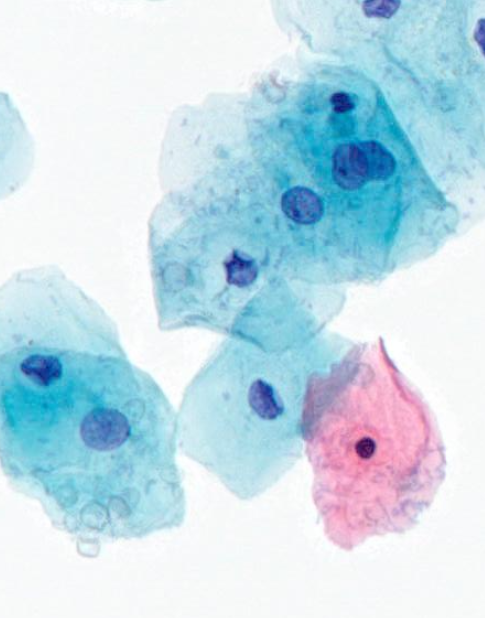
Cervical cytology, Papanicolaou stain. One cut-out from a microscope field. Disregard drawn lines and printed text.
Read as intermediate squamous cell(s).